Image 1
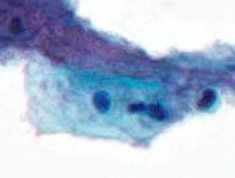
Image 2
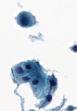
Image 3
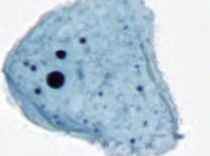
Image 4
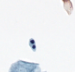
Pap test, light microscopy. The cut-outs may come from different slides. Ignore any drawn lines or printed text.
Image 1: intermediate squamous cell(s)
Image 2: parabasal cell(s)
Image 3: superficial squamous cell(s)
Image 4: polymorphonuclear neutrophil(s)